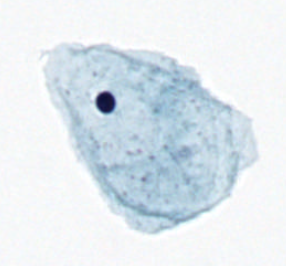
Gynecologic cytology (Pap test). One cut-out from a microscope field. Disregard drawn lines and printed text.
Finding: superficial squamous cell(s)
Category: normal cellular component